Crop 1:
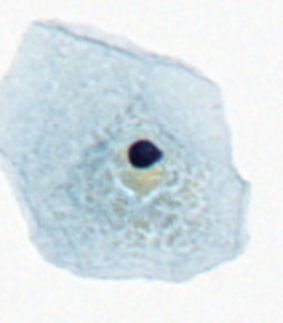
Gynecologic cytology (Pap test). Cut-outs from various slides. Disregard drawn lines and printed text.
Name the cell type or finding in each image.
Read as superficial squamous cell(s).
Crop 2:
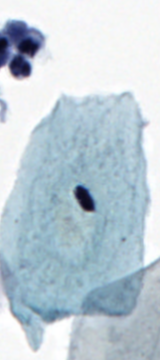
Superficial squamous cell(s). Category: normal cellular component.
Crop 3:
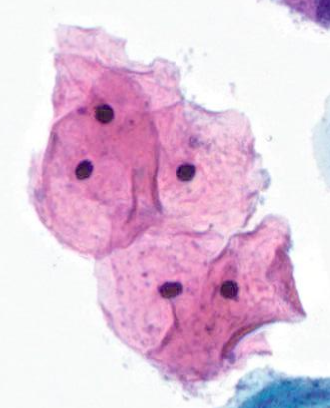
Interpretation: superficial squamous cell(s).
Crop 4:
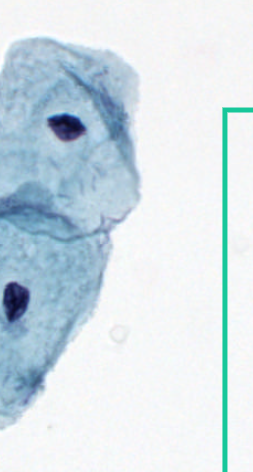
This shows intermediate squamous cell(s).
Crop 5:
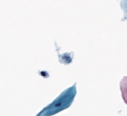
Interpretation: Trichomonas vaginalis.